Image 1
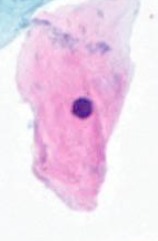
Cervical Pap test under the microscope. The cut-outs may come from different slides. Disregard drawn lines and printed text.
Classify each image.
This shows superficial squamous cell(s).
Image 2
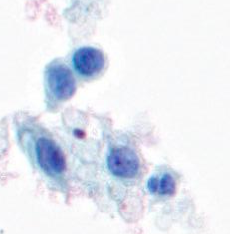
High-grade squamous intraepithelial lesion (HSIL). Category: epithelial cell abnormality, squamous.
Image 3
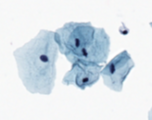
Superficial squamous cell(s).
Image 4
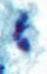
The finding here is polymorphonuclear neutrophil(s).
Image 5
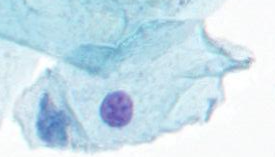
Intermediate squamous cell(s).
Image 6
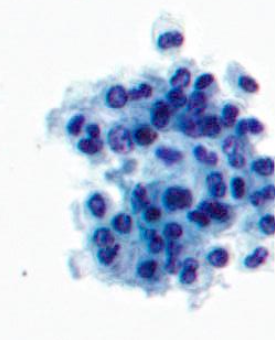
Polymorphonuclear neutrophil(s).